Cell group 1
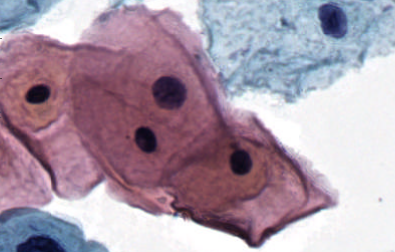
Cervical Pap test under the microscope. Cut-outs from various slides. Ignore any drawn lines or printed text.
Read as superficial squamous cell(s).
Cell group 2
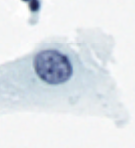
Seen here: intermediate squamous cell(s) (category: normal cellular component).
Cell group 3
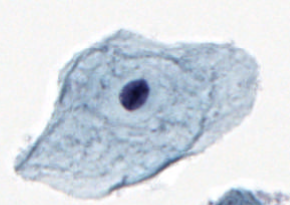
Read as superficial squamous cell(s).
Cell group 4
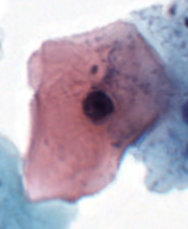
Interpretation: superficial squamous cell(s).
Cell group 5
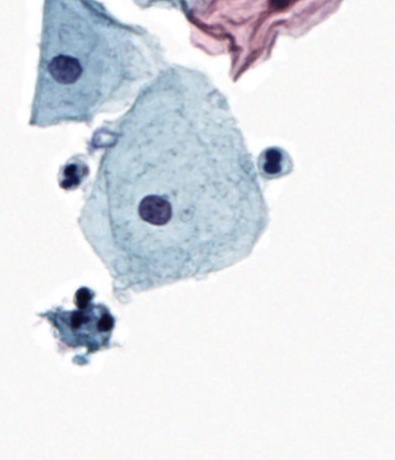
Seen here: intermediate squamous cell(s) (category: normal cellular component).
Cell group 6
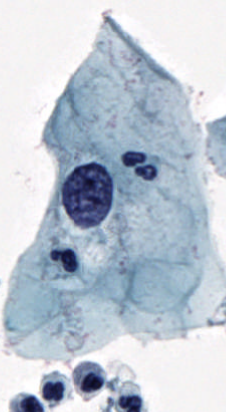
The finding here is ASC-US.